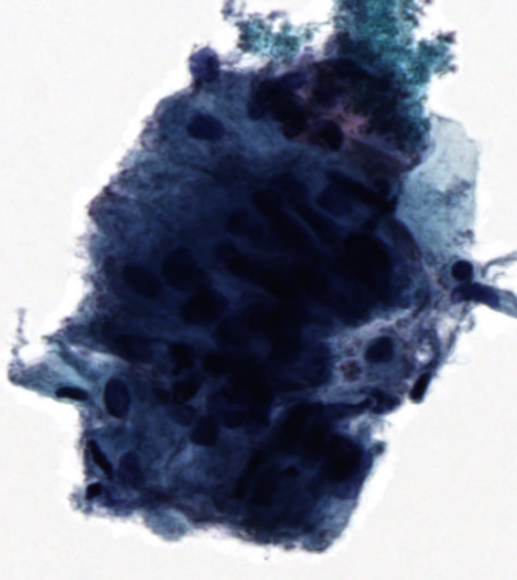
Cervical Pap test under the microscope.
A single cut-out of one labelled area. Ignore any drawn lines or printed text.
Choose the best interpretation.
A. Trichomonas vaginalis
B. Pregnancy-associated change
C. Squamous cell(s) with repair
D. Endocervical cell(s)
D. Endocervical cell(s)